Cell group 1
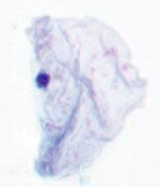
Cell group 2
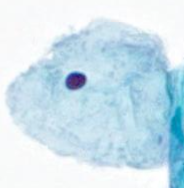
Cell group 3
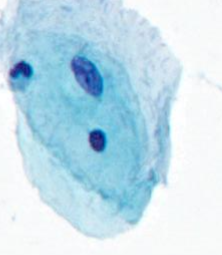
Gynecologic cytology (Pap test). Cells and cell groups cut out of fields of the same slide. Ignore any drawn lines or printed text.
Cell group 1: superficial squamous cell(s)
Cell group 2: superficial squamous cell(s)
Cell group 3: superficial squamous cell(s)